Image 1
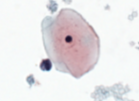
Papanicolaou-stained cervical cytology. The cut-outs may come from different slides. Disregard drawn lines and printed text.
Finding: superficial squamous cell(s)
Category: normal cellular component
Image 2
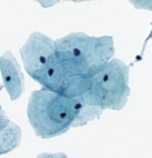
Finding: intermediate squamous cell(s)
Category: normal cellular component